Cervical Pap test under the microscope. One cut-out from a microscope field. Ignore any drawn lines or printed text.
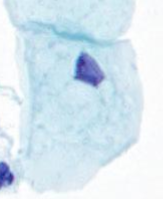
Read as intermediate squamous cell(s).